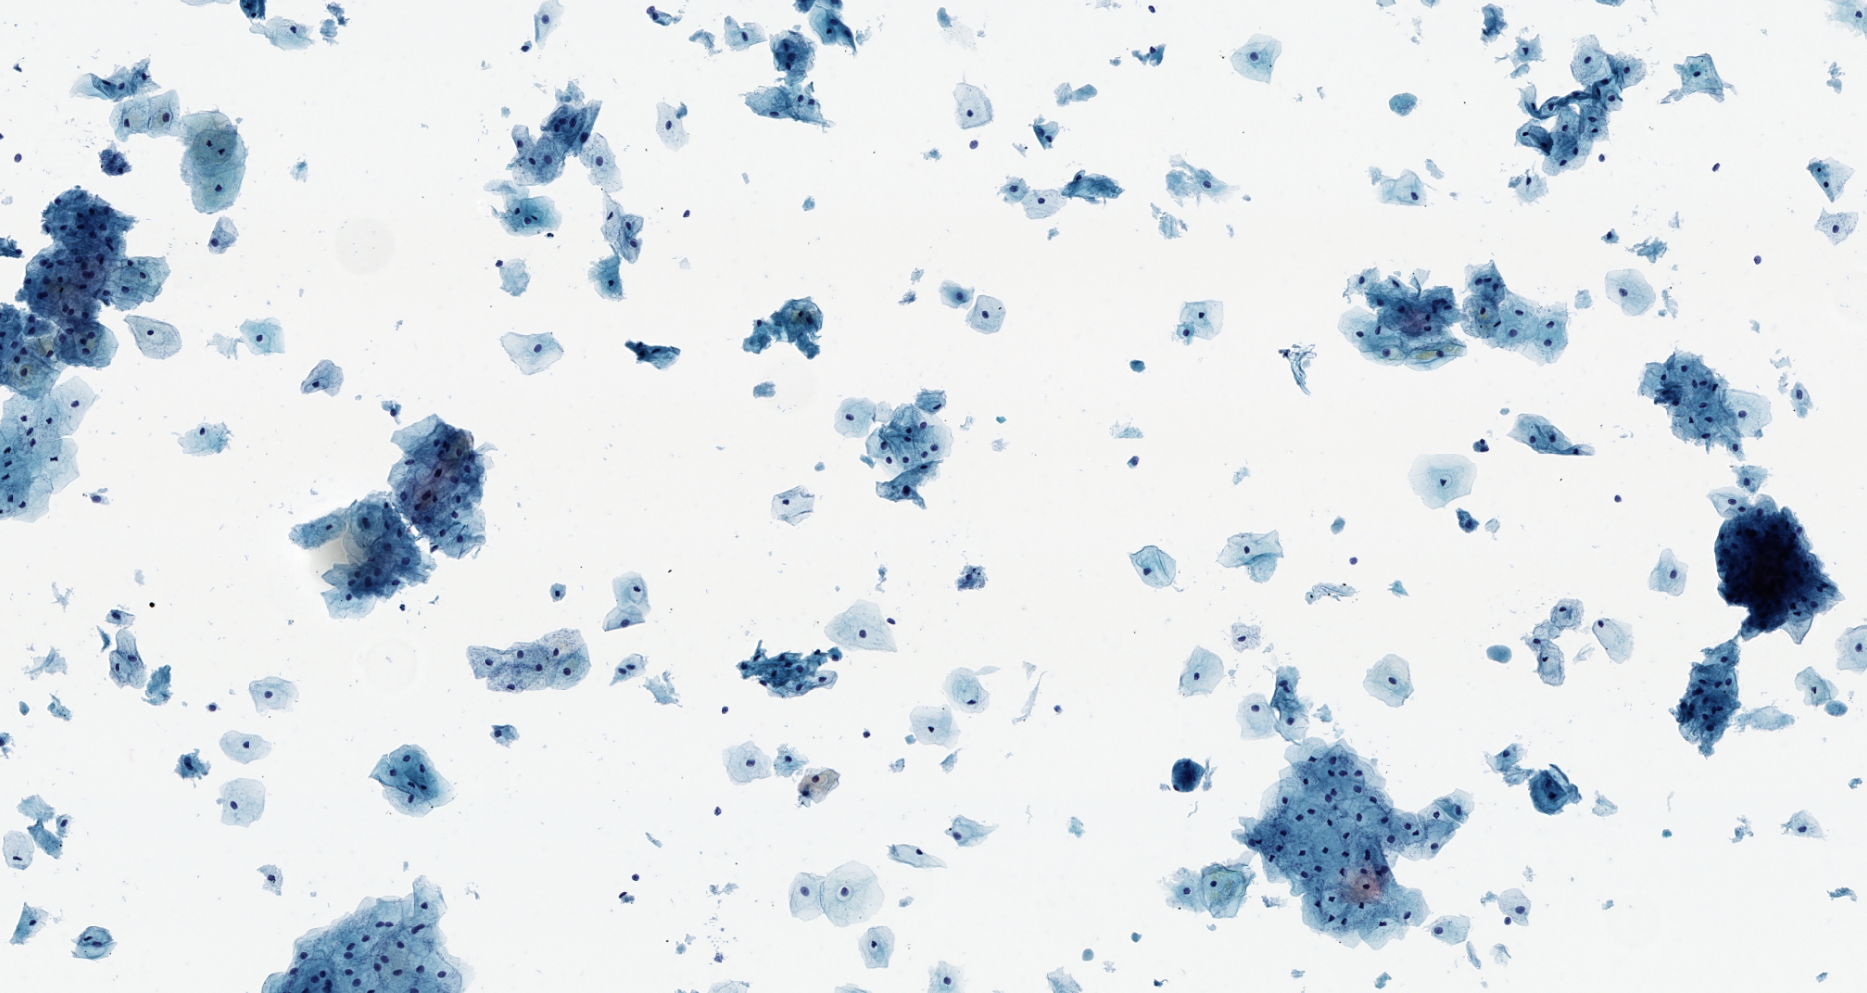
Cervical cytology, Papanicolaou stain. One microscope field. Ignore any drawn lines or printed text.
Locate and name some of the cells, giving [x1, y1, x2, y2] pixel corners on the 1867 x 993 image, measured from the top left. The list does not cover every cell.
Intermediate squamous cell(s) at [208, 665, 313, 836]
Intermediate squamous cell(s) at [811, 574, 913, 673]